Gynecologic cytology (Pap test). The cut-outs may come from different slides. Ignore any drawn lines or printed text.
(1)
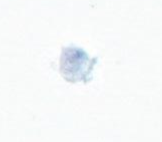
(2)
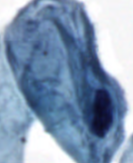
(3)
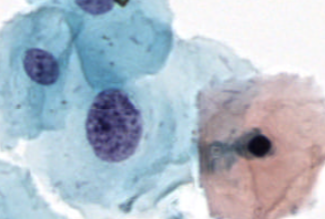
Image 1: Trichomonas vaginalis
Image 2: superficial squamous cell(s)
Image 3: atypical squamous cells of undetermined significance (ASC-US)